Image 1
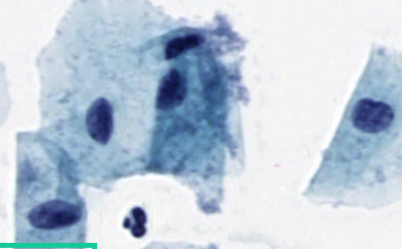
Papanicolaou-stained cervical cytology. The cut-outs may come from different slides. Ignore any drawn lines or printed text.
Intermediate squamous cell(s).
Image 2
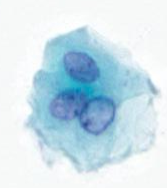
The finding here is intermediate squamous cell(s).
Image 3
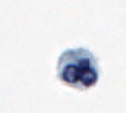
This shows polymorphonuclear neutrophil(s).
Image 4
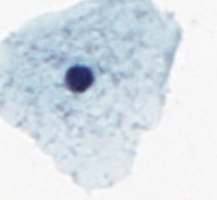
Read as superficial squamous cell(s).
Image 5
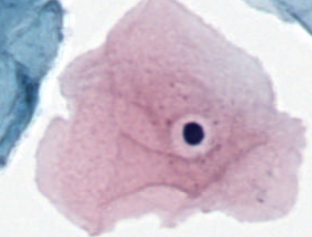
Seen here: superficial squamous cell(s) (category: normal cellular component).